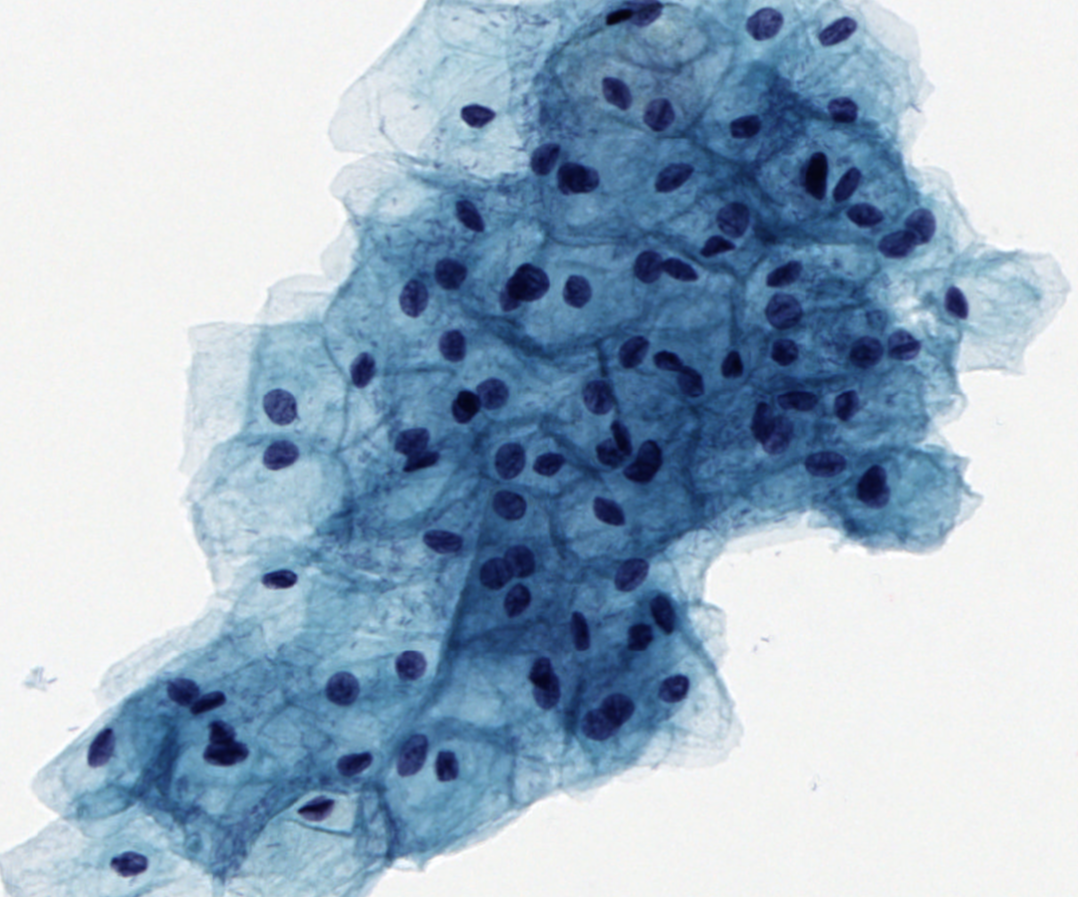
Papanicolaou-stained cervical cytology.
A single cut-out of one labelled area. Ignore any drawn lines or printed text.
The finding here is intermediate squamous cell(s).